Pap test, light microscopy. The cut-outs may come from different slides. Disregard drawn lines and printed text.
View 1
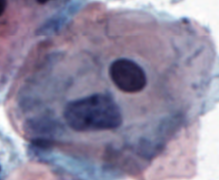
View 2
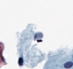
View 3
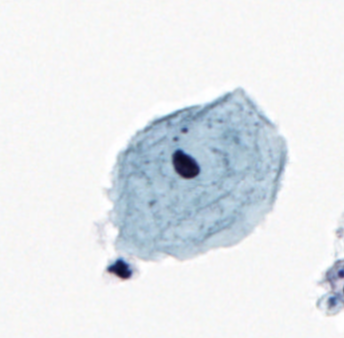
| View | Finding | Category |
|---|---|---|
| 1 | superficial squamous cell(s) | normal cellular component |
| 2 | Trichomonas vaginalis | organism |
| 3 | intermediate squamous cell(s) | normal cellular component |